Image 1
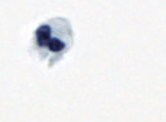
Cervical cytology, Papanicolaou stain.
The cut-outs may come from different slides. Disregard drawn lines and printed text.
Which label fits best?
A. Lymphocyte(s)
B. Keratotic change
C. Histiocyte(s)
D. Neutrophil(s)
D. Neutrophil(s)
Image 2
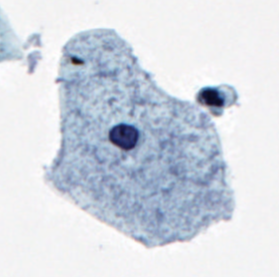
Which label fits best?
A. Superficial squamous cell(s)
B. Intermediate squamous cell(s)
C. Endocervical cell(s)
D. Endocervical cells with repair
B. Intermediate squamous cell(s)